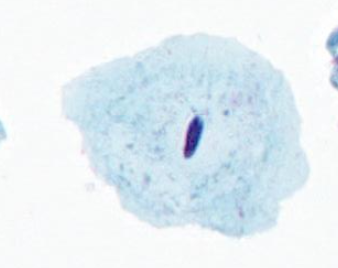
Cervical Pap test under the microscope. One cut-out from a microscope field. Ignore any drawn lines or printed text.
Read as superficial squamous cell(s).